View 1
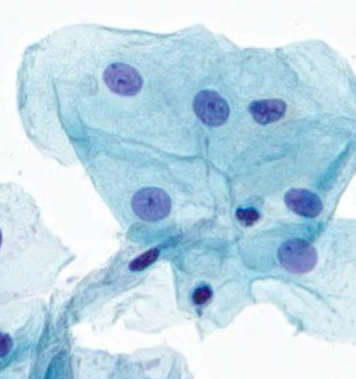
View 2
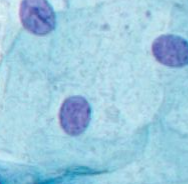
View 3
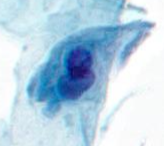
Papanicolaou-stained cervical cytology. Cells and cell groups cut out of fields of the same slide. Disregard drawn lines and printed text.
View 1: intermediate squamous cell(s)
View 2: intermediate squamous cell(s)
View 3: squamous metaplasia